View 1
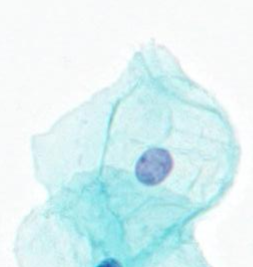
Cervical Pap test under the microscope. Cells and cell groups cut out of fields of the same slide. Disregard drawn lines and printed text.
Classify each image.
Interpretation: intermediate squamous cell(s).
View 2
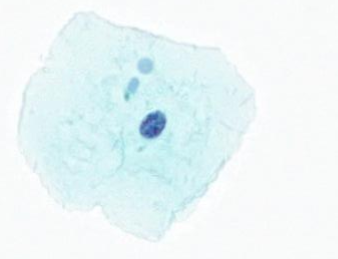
Superficial squamous cell(s). Category: normal cellular component.
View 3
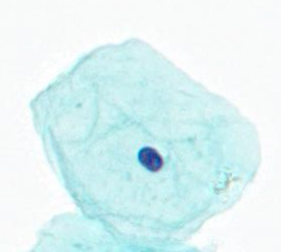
Read as superficial squamous cell(s).
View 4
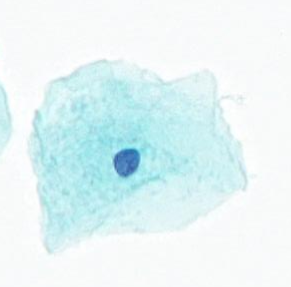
Interpretation: intermediate squamous cell(s).
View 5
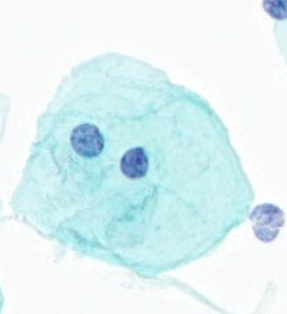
Interpretation: intermediate squamous cell(s).
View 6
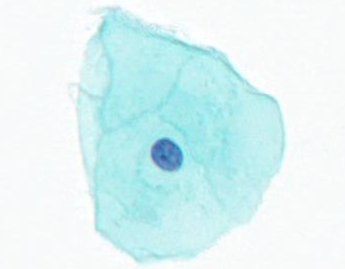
Intermediate squamous cell(s). Category: normal cellular component.